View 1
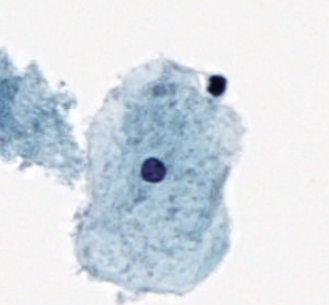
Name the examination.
Cervical cytology, Papanicolaou stain.
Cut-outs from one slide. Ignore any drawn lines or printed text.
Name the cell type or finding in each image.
This shows Gardnerella vaginalis.
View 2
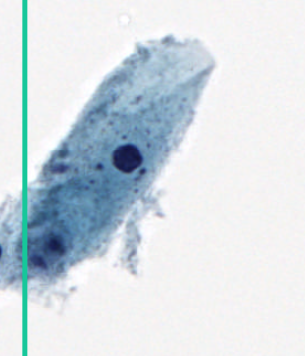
Read as Gardnerella vaginalis.
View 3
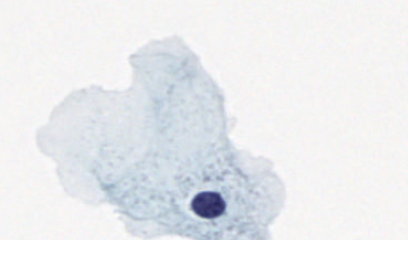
Interpretation: intermediate squamous cell(s).
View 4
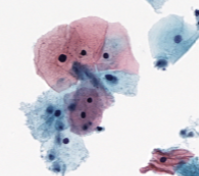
The finding here is Gardnerella vaginalis.